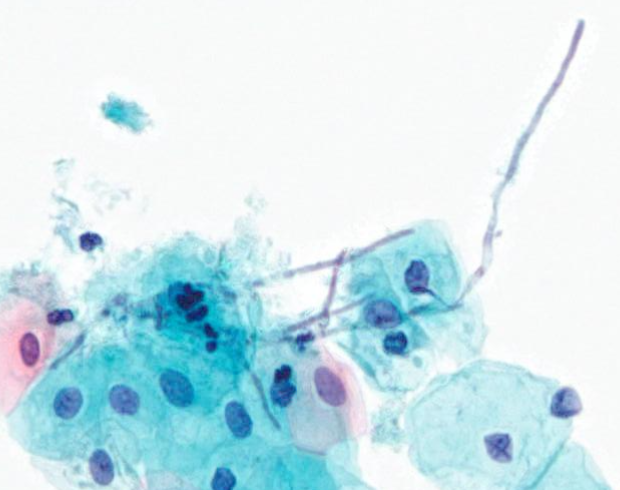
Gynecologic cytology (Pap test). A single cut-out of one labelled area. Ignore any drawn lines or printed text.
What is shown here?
Candida spp. Category: organism.